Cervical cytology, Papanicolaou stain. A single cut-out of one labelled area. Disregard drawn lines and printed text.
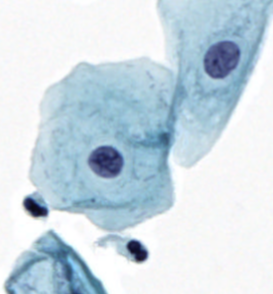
Finding: intermediate squamous cell(s)
Category: normal cellular component